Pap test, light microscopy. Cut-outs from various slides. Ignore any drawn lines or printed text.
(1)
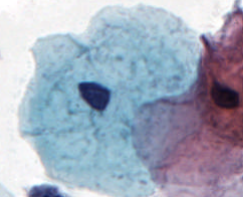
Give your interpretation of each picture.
Interpretation: superficial squamous cell(s).
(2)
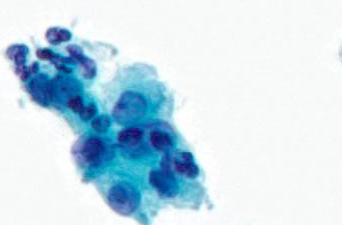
Squamous metaplasia. Category: non-neoplastic finding.
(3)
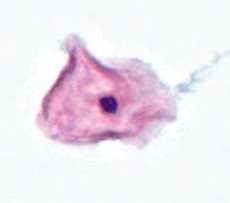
This shows superficial squamous cell(s).
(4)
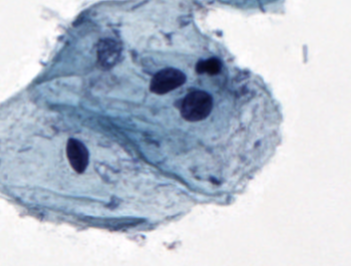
Intermediate squamous cell(s).